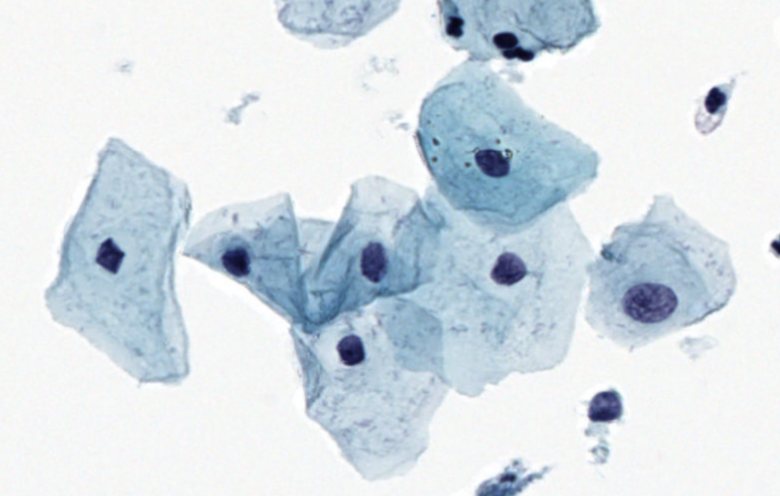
Cervical Pap test under the microscope.
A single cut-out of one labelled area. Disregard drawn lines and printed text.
The finding here is intermediate squamous cell(s).